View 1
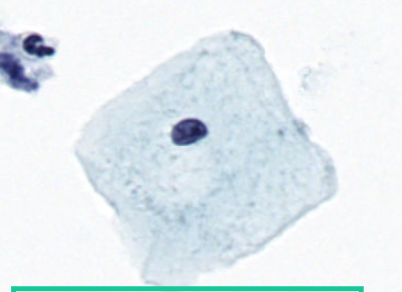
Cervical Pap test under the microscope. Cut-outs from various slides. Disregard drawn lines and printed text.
Finding: intermediate squamous cell(s)
Category: normal cellular component
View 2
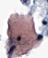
Finding: superficial squamous cell(s)
Category: normal cellular component
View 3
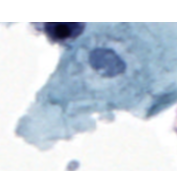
Finding: intermediate squamous cell(s)
Category: normal cellular component